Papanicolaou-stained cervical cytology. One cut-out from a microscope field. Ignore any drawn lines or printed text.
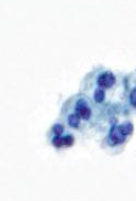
Finding: polymorphonuclear neutrophil(s)